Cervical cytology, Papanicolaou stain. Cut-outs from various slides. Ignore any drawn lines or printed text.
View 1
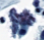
Interpretation: polymorphonuclear neutrophil(s).
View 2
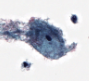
The finding here is Gardnerella vaginalis.
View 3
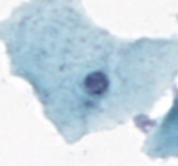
This shows superficial squamous cell(s).
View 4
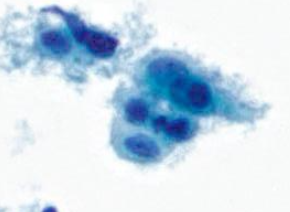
This shows parabasal cell(s).
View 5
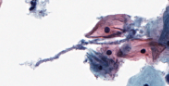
Interpretation: Candida spp.